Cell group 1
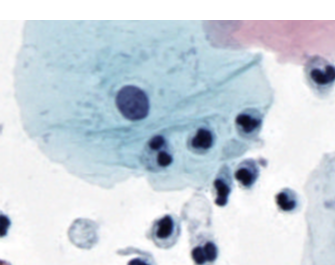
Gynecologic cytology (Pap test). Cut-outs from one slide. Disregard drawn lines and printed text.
Read as intermediate squamous cell(s).
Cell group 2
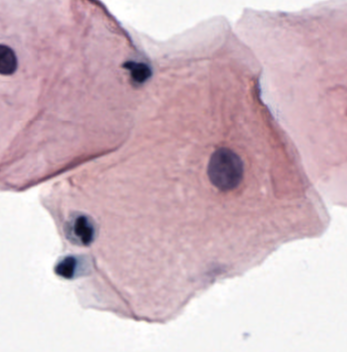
The finding here is intermediate squamous cell(s).
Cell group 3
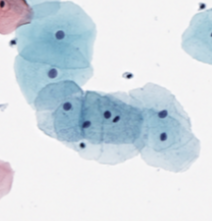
The finding here is intermediate squamous cell(s).